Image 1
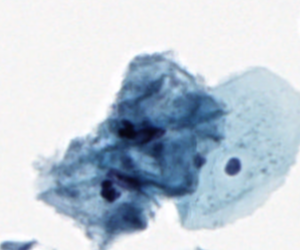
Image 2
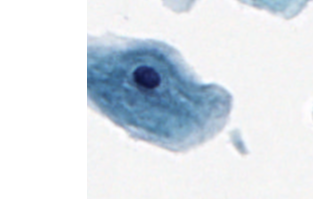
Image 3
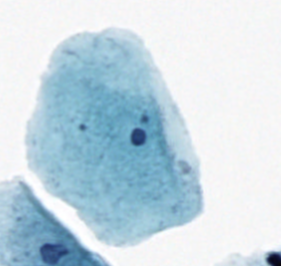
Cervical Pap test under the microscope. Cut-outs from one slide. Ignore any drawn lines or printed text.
{"image_1": "intermediate squamous cell(s)", "image_2": "intermediate squamous cell(s)", "image_3": "superficial squamous cell(s)"}